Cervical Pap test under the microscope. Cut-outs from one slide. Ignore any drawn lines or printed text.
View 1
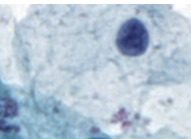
Read as intermediate squamous cell(s).
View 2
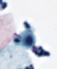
Seen here: squamous metaplasia (category: non-neoplastic finding).